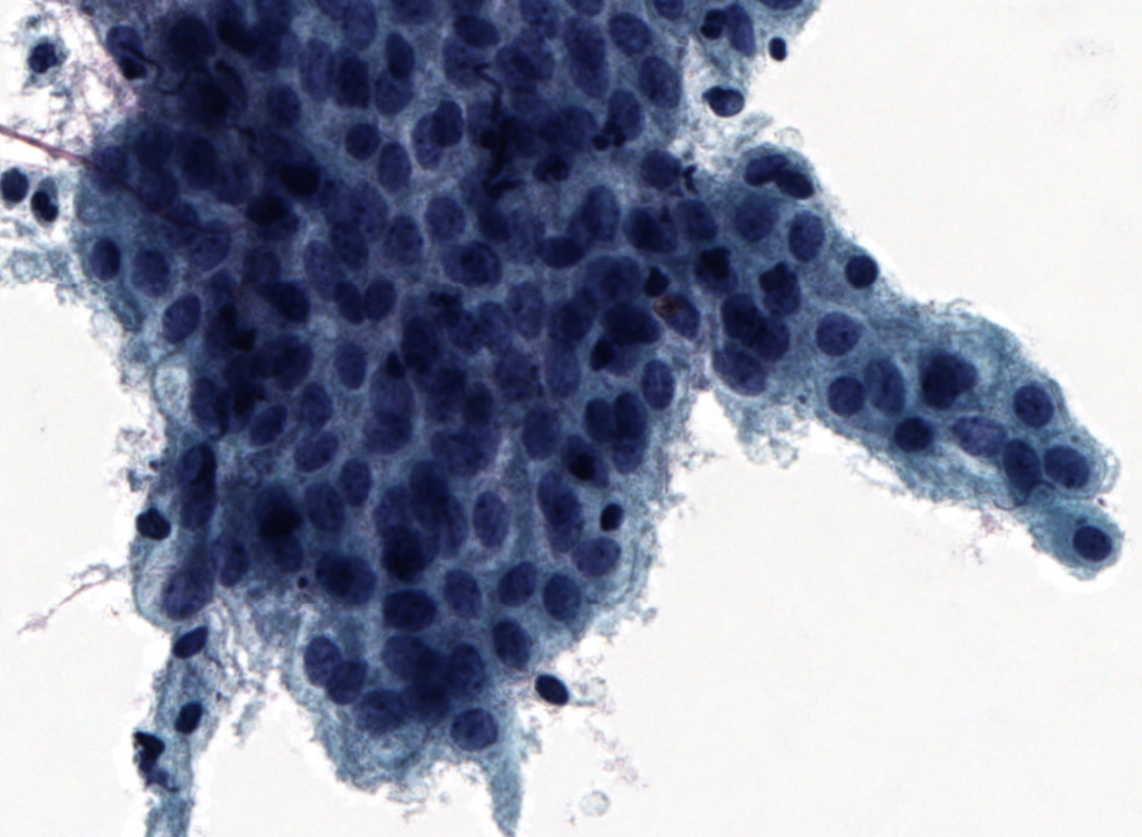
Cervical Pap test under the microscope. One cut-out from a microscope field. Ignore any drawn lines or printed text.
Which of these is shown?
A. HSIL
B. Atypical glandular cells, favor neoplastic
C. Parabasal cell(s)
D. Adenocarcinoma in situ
C. Parabasal cell(s)